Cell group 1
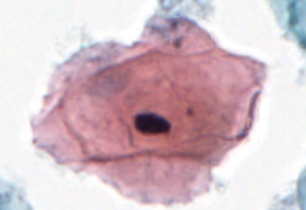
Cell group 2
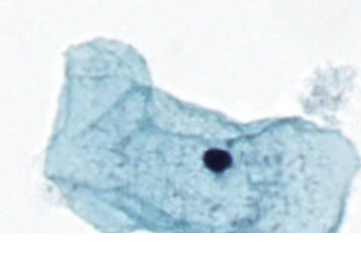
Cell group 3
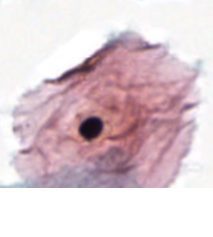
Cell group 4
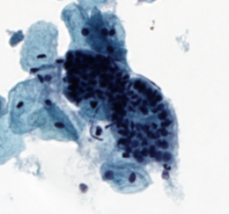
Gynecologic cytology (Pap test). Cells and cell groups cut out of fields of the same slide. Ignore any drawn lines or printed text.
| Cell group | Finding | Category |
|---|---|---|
| 1 | superficial squamous cell(s) | normal cellular component |
| 2 | superficial squamous cell(s) | normal cellular component |
| 3 | superficial squamous cell(s) | normal cellular component |
| 4 | endocervical glandular cell(s) | normal cellular component |